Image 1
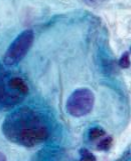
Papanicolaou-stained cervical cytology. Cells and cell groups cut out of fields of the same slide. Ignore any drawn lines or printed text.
{"finding": "intermediate squamous cell(s)", "category": "normal cellular component"}
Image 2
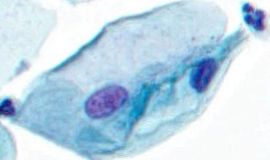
{"finding": "intermediate squamous cell(s)", "category": "normal cellular component"}
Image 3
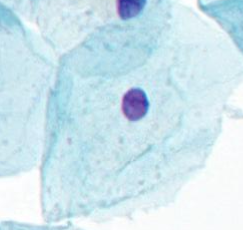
{"finding": "intermediate squamous cell(s)", "category": "normal cellular component"}